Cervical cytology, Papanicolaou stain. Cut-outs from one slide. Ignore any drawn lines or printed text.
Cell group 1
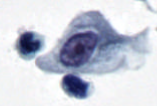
{"finding": "atypical glandular cells, favor neoplastic", "category": "epithelial cell abnormality, glandular"}
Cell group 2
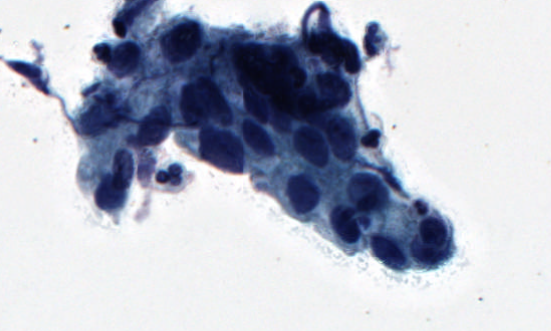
{"finding": "endocervical cell(s)", "category": "normal cellular component"}
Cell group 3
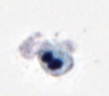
{"finding": "neutrophil(s)"}
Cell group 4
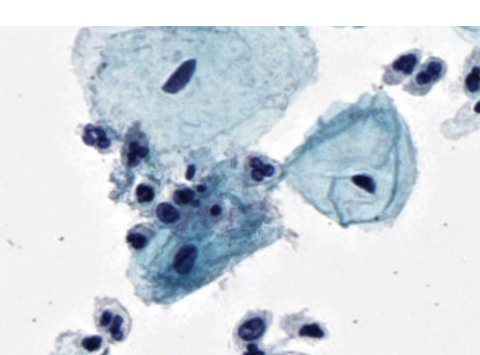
{"finding": "intermediate squamous cell(s)", "category": "normal cellular component"}
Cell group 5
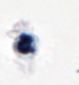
{"finding": "neutrophil(s)"}
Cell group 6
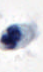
{"finding": "neutrophil(s)"}